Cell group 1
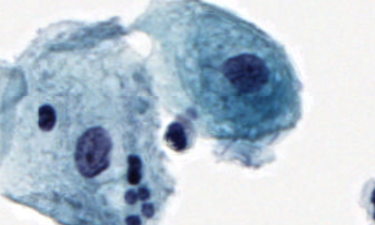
Cervical cytology, Papanicolaou stain.
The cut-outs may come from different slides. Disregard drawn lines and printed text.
Read as intermediate squamous cell(s).
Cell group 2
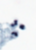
Interpretation: polymorphonuclear neutrophil(s).
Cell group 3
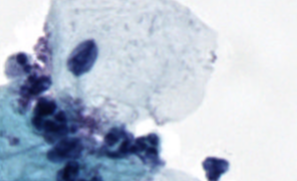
This shows intermediate squamous cell(s).
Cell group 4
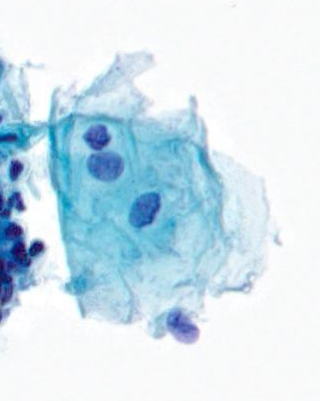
Intermediate squamous cell(s).
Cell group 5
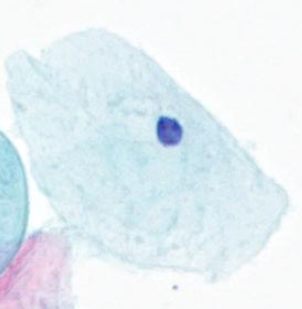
Superficial squamous cell(s).
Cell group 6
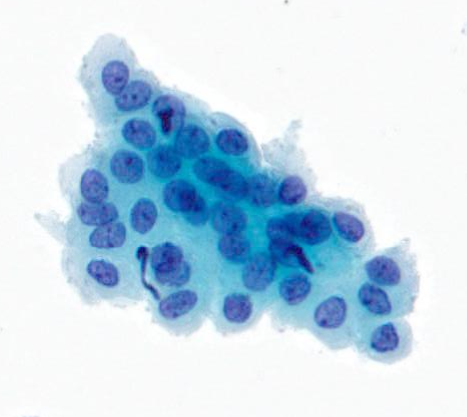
Squamous metaplasia. Category: non-neoplastic finding.